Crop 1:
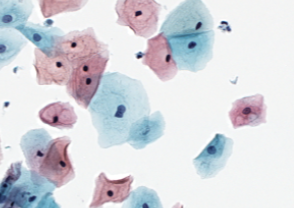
Pap test, light microscopy.
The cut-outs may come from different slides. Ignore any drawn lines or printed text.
Read as intermediate squamous cell(s).
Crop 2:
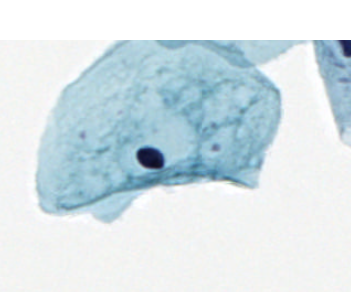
Superficial squamous cell(s).